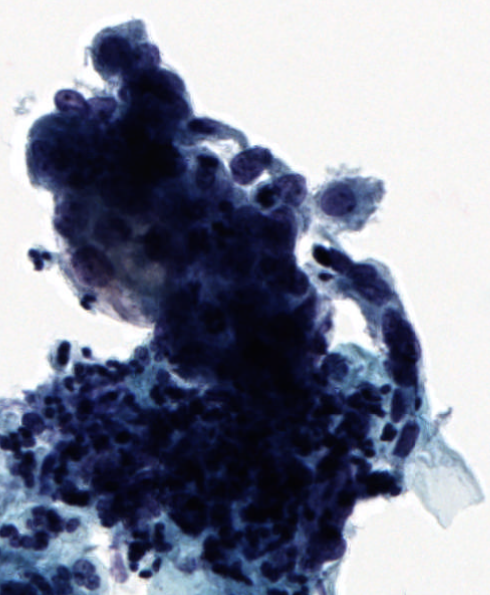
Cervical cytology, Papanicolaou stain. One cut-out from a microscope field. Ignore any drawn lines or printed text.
HSIL. Category: epithelial cell abnormality, squamous.